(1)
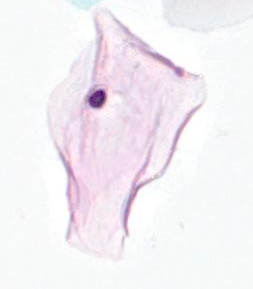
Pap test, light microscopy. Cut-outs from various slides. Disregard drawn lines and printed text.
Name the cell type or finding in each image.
Superficial squamous cell(s). Category: normal cellular component.
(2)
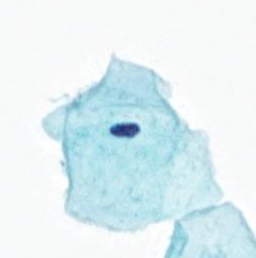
Seen here: superficial squamous cell(s) (category: normal cellular component).
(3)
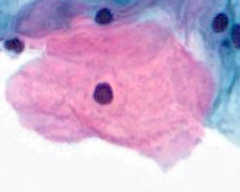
Read as superficial squamous cell(s).
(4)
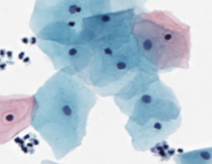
Read as intermediate squamous cell(s).
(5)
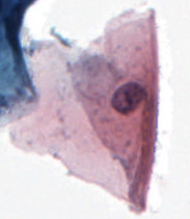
This shows superficial squamous cell(s).
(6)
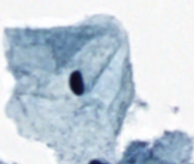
The finding here is superficial squamous cell(s).